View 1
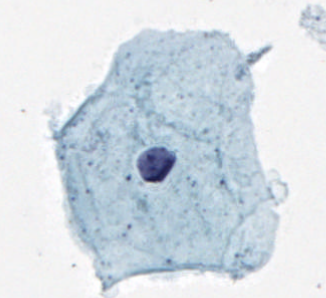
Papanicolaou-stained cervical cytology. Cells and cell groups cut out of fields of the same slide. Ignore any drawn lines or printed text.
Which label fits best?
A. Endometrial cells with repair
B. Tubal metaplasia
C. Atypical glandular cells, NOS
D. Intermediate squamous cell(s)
D. Intermediate squamous cell(s)
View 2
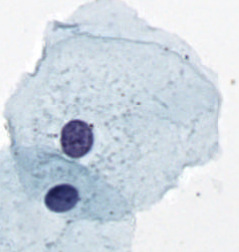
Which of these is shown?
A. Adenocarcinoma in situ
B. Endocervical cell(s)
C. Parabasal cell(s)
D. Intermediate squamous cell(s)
D. Intermediate squamous cell(s)